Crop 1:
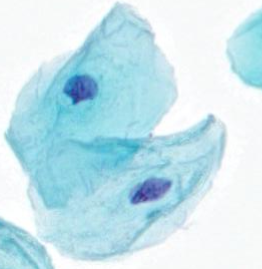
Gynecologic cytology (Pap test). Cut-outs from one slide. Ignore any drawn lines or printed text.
Intermediate squamous cell(s). Category: normal cellular component.
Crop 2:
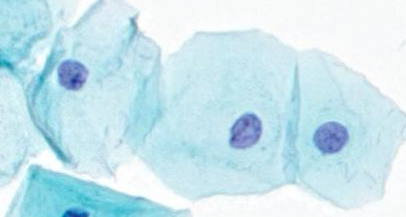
The finding here is intermediate squamous cell(s).